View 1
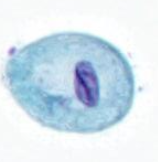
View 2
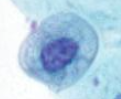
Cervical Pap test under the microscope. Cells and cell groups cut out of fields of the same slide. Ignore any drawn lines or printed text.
View 1: squamous metaplasia
View 2: squamous metaplasia